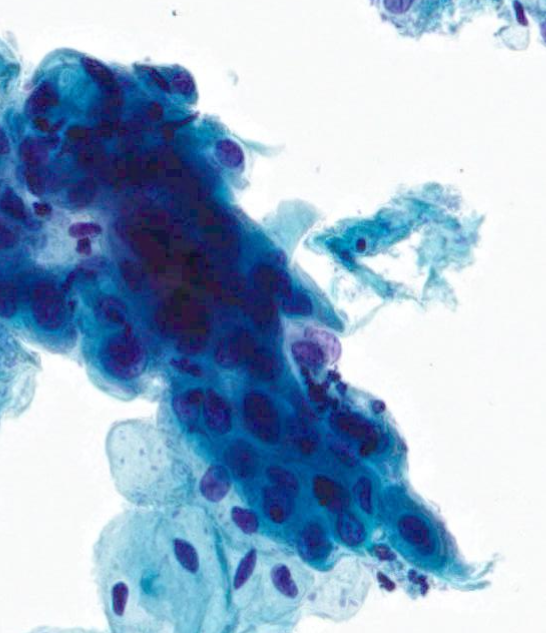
Gynecologic cytology (Pap test).
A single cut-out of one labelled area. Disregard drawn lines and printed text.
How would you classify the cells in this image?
HSIL. Category: epithelial cell abnormality, squamous.